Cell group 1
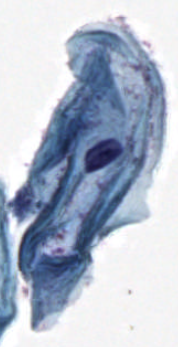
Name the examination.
Cervical Pap test under the microscope.
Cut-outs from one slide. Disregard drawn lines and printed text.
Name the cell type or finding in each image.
Intermediate squamous cell(s). Category: normal cellular component.
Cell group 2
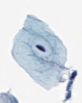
Intermediate squamous cell(s). Category: normal cellular component.
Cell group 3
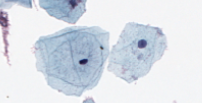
Interpretation: intermediate squamous cell(s).
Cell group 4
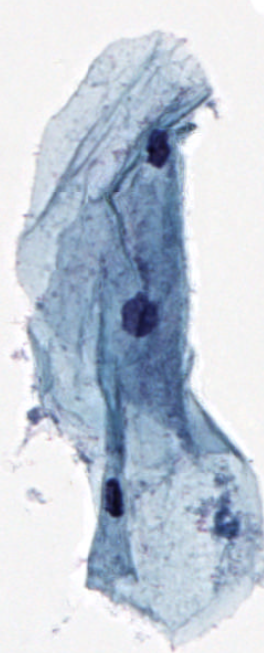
The finding here is intermediate squamous cell(s).
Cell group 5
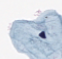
The finding here is intermediate squamous cell(s).
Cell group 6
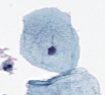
This shows intermediate squamous cell(s).